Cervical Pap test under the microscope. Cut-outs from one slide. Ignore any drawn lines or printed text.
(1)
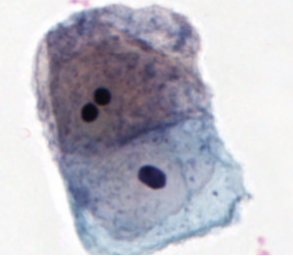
Read as superficial squamous cell(s).
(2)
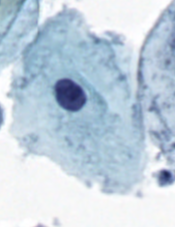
Seen here: intermediate squamous cell(s) (category: normal cellular component).
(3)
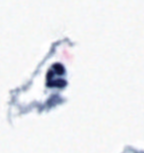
Read as neutrophil(s).
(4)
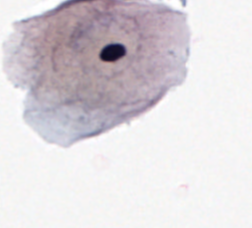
Superficial squamous cell(s).
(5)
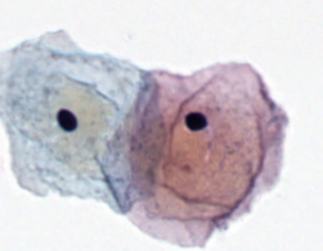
Read as superficial squamous cell(s).
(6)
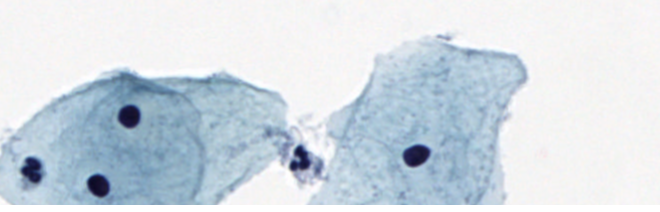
Read as superficial squamous cell(s).
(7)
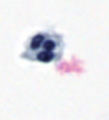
The finding here is neutrophil(s).
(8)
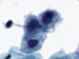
Interpretation: squamous metaplasia.